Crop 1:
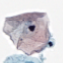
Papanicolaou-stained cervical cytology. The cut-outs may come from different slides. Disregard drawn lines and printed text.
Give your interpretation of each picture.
The finding here is superficial squamous cell(s).
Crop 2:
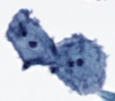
Interpretation: Gardnerella vaginalis (shift in flora suggestive of bacterial vaginosis).
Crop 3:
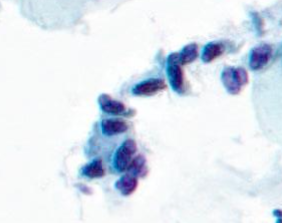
Interpretation: neutrophil(s).
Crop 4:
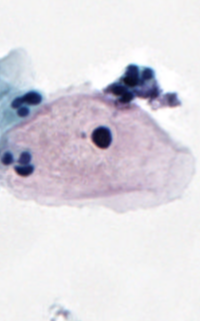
Interpretation: superficial squamous cell(s).